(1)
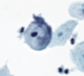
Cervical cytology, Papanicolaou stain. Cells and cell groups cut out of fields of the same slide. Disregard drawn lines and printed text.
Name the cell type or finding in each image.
The finding here is squamous metaplasia.
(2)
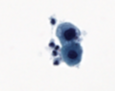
Atypical squamous cells, cannot exclude HSIL (ASC-H). Category: epithelial cell abnormality, squamous.
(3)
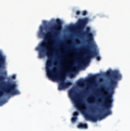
Shift in flora suggestive of bacterial vaginosis.
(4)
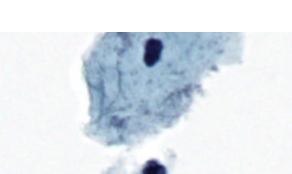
This shows intermediate squamous cell(s).
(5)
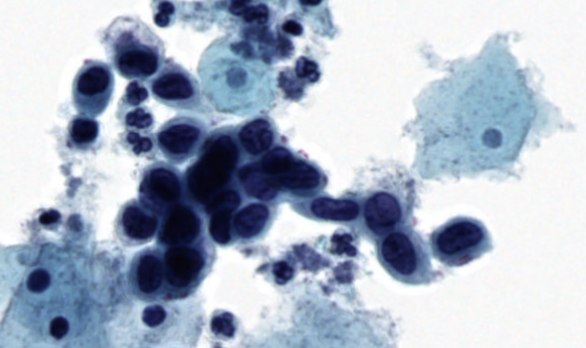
HSIL. Category: epithelial cell abnormality, squamous.
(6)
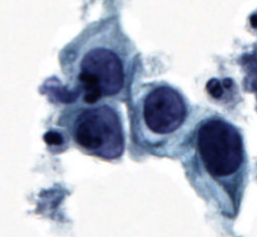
The finding here is atypical squamous cells, cannot exclude HSIL (ASC-H).
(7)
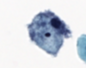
This shows shift in flora suggestive of bacterial vaginosis.
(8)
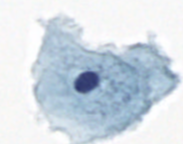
Intermediate squamous cell(s). Category: normal cellular component.